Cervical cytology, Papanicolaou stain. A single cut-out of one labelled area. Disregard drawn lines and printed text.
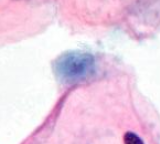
Trichomonas vaginalis. Category: organism.